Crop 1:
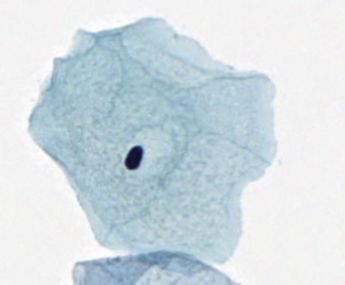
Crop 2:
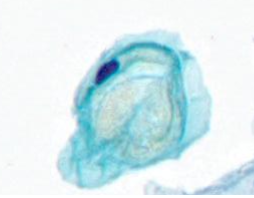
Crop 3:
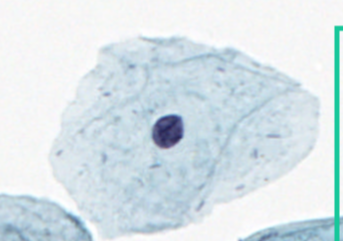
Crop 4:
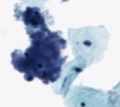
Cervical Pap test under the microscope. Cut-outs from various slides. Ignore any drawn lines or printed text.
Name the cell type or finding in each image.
Crop 1: intermediate squamous cell(s)
Crop 2: superficial squamous cell(s)
Crop 3: intermediate squamous cell(s)
Crop 4: Gardnerella vaginalis